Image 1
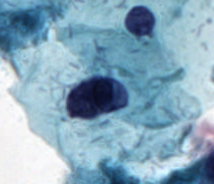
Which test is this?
Papanicolaou-stained cervical cytology.
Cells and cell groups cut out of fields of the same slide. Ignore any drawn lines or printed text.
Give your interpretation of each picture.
Read as LSIL.
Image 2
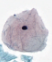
The finding here is superficial squamous cell(s).
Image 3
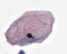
The finding here is superficial squamous cell(s).
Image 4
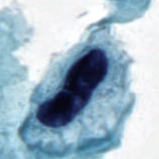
Seen here: LSIL (category: epithelial cell abnormality, squamous).
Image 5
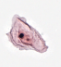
Seen here: superficial squamous cell(s) (category: normal cellular component).
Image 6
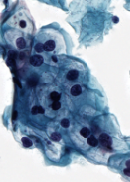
Read as LSIL.
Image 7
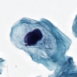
Seen here: LSIL (category: epithelial cell abnormality, squamous).